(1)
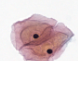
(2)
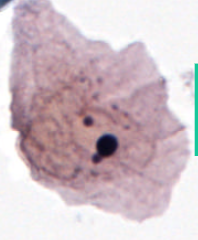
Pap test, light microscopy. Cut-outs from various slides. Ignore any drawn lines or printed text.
Image 1: superficial squamous cell(s)
Image 2: superficial squamous cell(s)